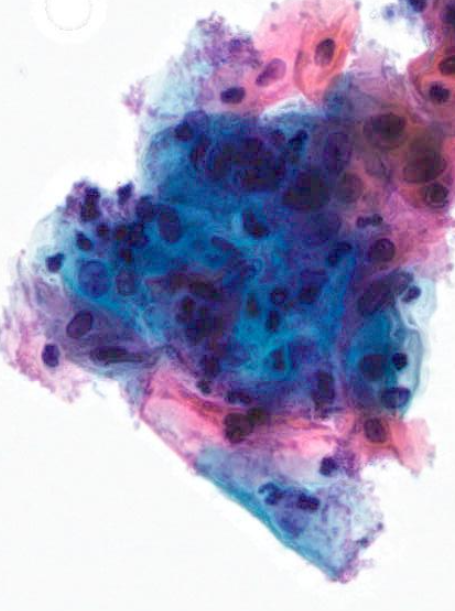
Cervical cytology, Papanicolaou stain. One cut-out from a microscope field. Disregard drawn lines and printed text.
Read as keratotic change.